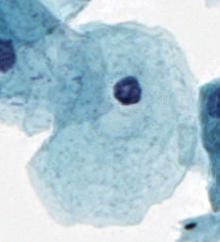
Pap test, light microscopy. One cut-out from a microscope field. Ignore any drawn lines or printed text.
Seen here: intermediate squamous cell(s) (category: normal cellular component).